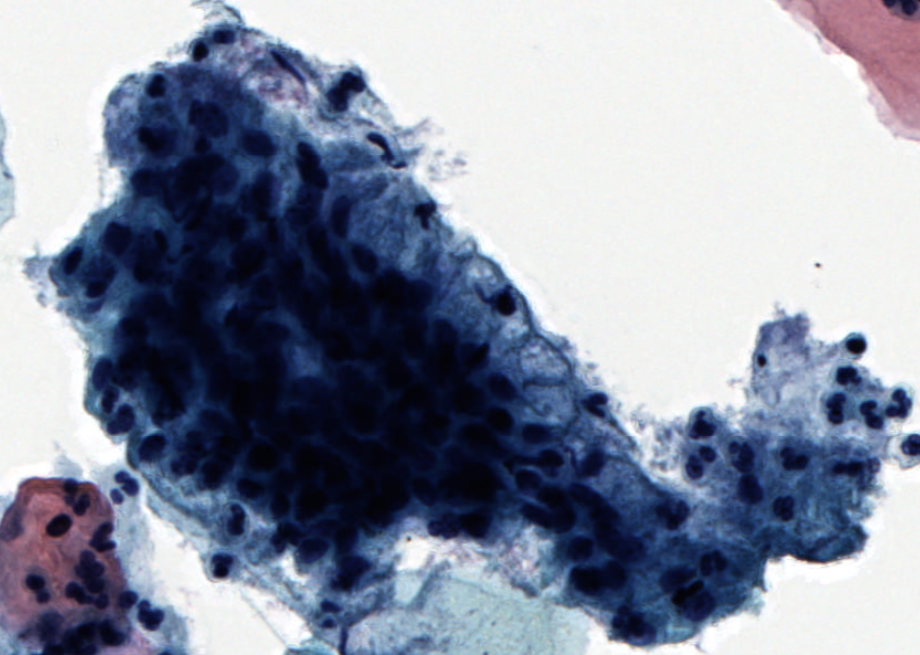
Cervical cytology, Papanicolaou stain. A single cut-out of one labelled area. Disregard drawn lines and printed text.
The finding here is endometrial cells.